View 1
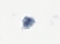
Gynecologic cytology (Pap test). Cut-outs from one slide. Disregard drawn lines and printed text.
{"finding": "Trichomonas vaginalis", "category": "organism"}
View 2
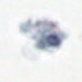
{"finding": "Trichomonas vaginalis", "category": "organism"}